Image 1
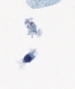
Cervical cytology, Papanicolaou stain.
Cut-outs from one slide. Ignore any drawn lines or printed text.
Polymorphonuclear neutrophil(s).
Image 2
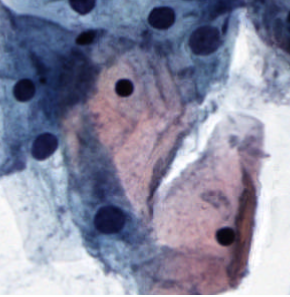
Read as superficial squamous cell(s).
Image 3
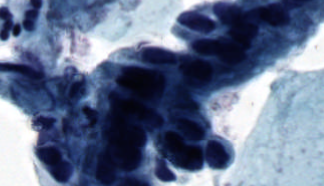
This shows endocervical cell(s).
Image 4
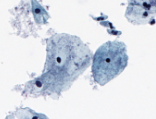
This shows shift in flora suggestive of bacterial vaginosis.
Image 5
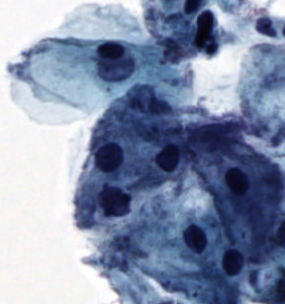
Seen here: shift in flora suggestive of bacterial vaginosis (category: organism).